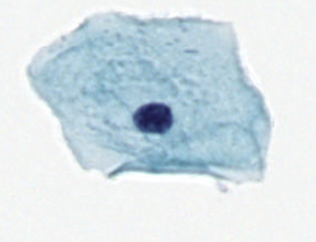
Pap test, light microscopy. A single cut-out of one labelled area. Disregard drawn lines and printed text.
{"finding": "intermediate squamous cell(s)", "category": "normal cellular component"}